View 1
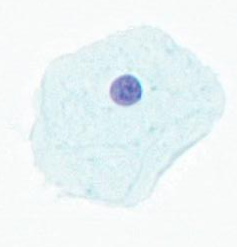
Papanicolaou-stained cervical cytology.
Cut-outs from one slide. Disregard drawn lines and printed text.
Seen here: intermediate squamous cell(s) (category: normal cellular component).
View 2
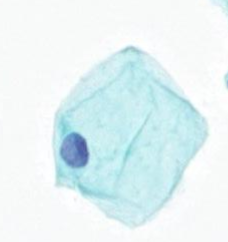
Read as intermediate squamous cell(s).
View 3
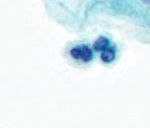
Read as polymorphonuclear neutrophil(s).
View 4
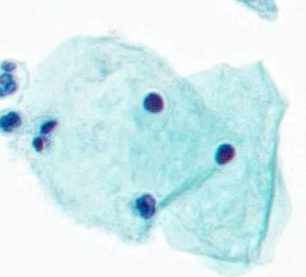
Seen here: superficial squamous cell(s) (category: normal cellular component).
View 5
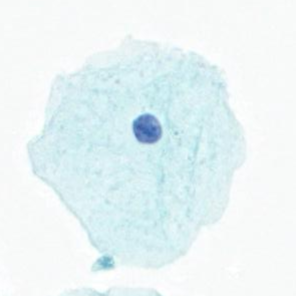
The finding here is intermediate squamous cell(s).
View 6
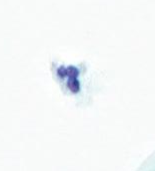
Interpretation: polymorphonuclear neutrophil(s).